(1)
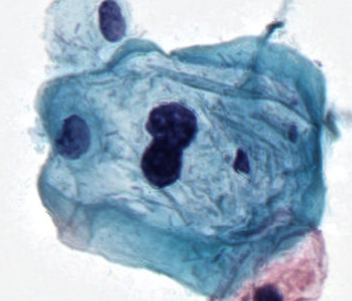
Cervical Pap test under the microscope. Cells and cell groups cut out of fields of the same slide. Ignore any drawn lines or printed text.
Finding: LSIL
Category: epithelial cell abnormality, squamous
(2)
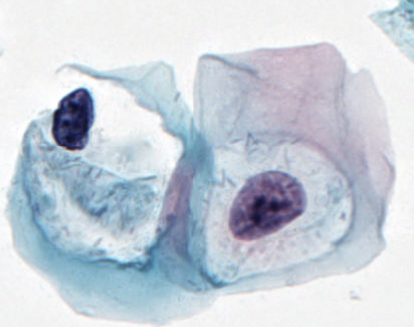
Finding: LSIL
Category: epithelial cell abnormality, squamous
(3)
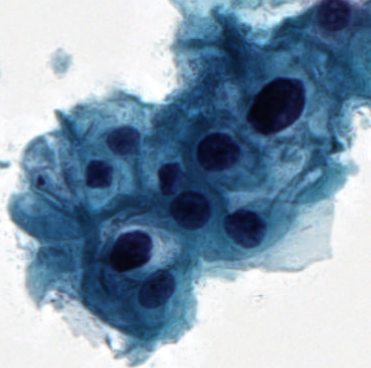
Finding: LSIL
Category: epithelial cell abnormality, squamous
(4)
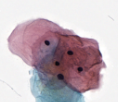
Finding: superficial squamous cell(s)
Category: normal cellular component
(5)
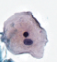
Finding: superficial squamous cell(s)
Category: normal cellular component